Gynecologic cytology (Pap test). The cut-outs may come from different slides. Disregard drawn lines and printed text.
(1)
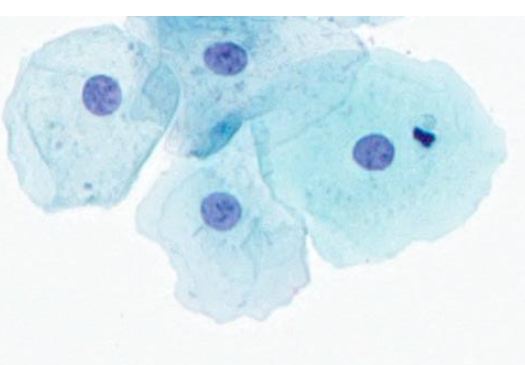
Finding: intermediate squamous cell(s)
Category: normal cellular component
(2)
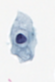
Finding: low-grade squamous intraepithelial lesion (LSIL)
Category: epithelial cell abnormality, squamous
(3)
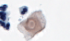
Finding: keratotic change
Category: non-neoplastic finding
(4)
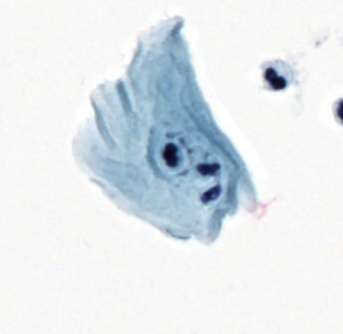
Finding: superficial squamous cell(s)
Category: normal cellular component
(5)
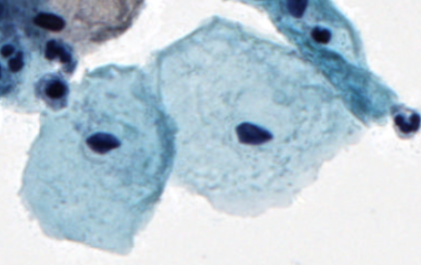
Finding: superficial squamous cell(s)
Category: normal cellular component
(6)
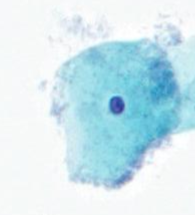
Finding: superficial squamous cell(s)
Category: normal cellular component